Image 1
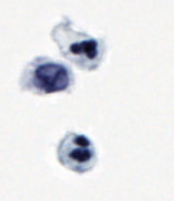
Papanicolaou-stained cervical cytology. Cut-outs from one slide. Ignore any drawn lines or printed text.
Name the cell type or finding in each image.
This shows neutrophil(s).
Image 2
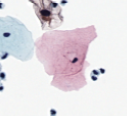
Interpretation: superficial squamous cell(s).
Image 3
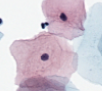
The finding here is superficial squamous cell(s).
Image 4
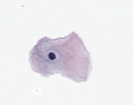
The finding here is superficial squamous cell(s).
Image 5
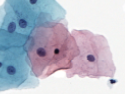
This shows superficial squamous cell(s).